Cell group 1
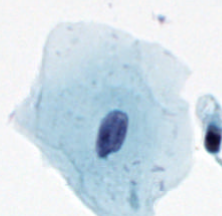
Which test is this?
Cervical Pap test under the microscope.
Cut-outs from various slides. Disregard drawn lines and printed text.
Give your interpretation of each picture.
Interpretation: intermediate squamous cell(s).
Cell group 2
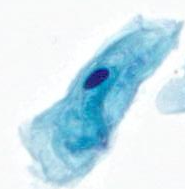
Superficial squamous cell(s).
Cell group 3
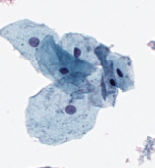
This shows intermediate squamous cell(s).
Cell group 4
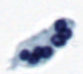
Polymorphonuclear neutrophil(s).